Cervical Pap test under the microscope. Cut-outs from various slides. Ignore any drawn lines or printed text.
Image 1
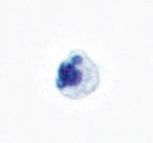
Finding: neutrophil(s)
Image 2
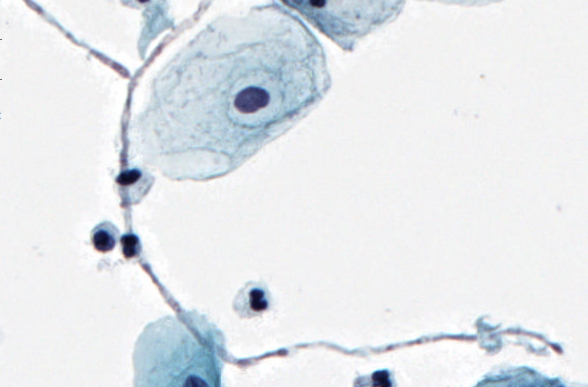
Finding: Candida spp.
Category: organism
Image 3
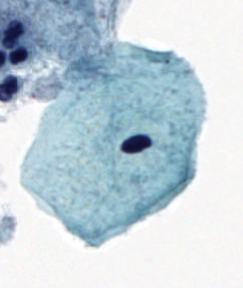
Finding: superficial squamous cell(s)
Category: normal cellular component
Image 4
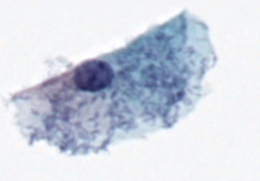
Finding: intermediate squamous cell(s)
Category: normal cellular component
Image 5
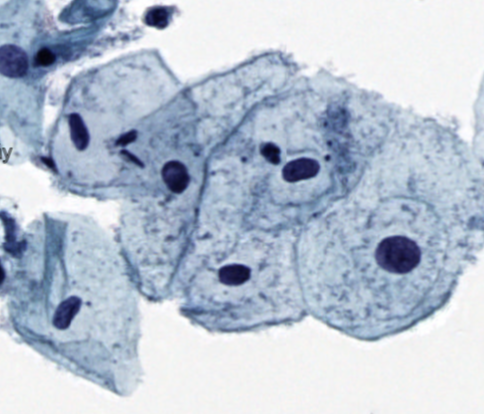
Finding: superficial squamous cell(s)
Category: normal cellular component
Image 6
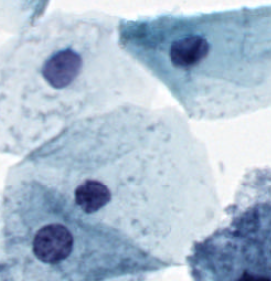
Finding: intermediate squamous cell(s)
Category: normal cellular component